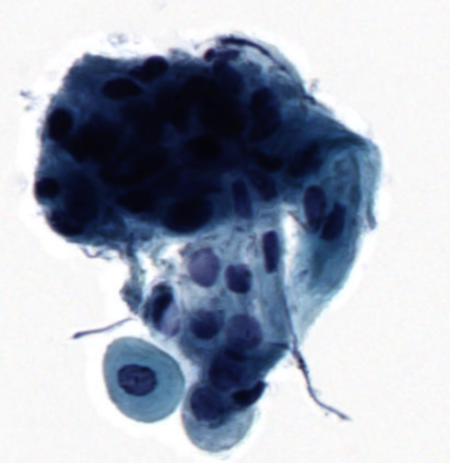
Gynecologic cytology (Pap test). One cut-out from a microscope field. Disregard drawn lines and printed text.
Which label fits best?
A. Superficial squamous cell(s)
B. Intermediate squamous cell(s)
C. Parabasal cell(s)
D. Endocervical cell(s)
D. Endocervical cell(s)